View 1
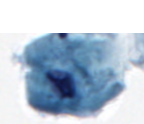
Cervical Pap test under the microscope.
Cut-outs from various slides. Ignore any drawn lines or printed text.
Finding: squamous metaplasia
Category: non-neoplastic finding
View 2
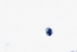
Finding: polymorphonuclear neutrophil(s)